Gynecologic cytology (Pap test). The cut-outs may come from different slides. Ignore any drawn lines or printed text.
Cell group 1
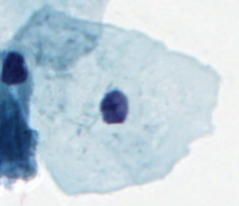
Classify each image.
Intermediate squamous cell(s). Category: normal cellular component.
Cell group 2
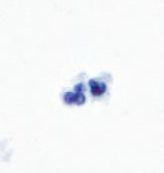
Interpretation: neutrophil(s).
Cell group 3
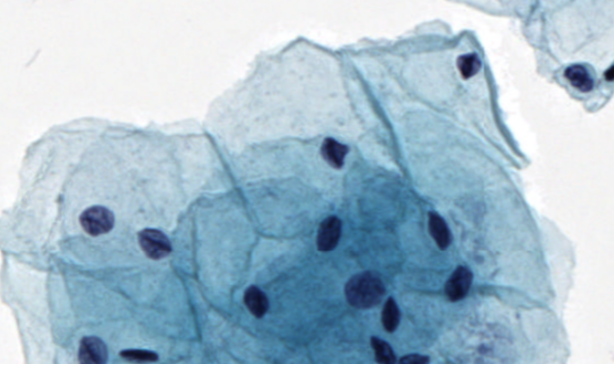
Intermediate squamous cell(s).
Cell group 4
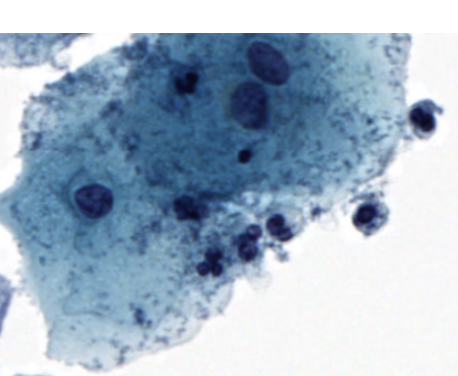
The finding here is shift in flora suggestive of bacterial vaginosis.